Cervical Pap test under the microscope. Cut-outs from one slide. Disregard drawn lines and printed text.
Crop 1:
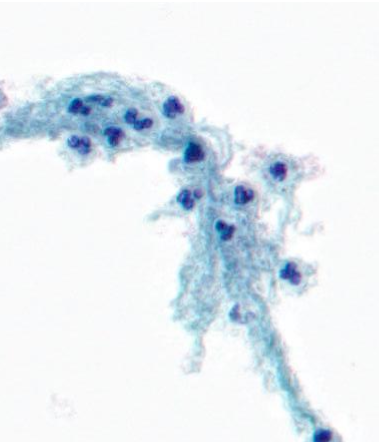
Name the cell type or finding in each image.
Read as polymorphonuclear neutrophil(s).
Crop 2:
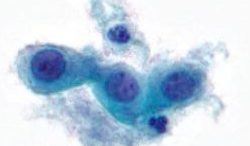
This shows ASC-H.
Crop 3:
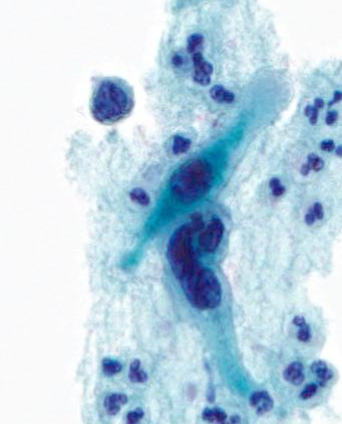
Squamous cell carcinoma (SCC). Category: epithelial cell abnormality, squamous.
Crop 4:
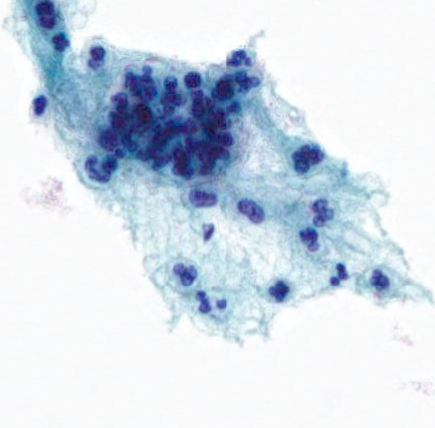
Polymorphonuclear neutrophil(s).
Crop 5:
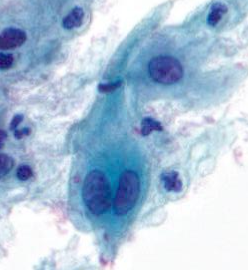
Seen here: squamous metaplasia (category: non-neoplastic finding).
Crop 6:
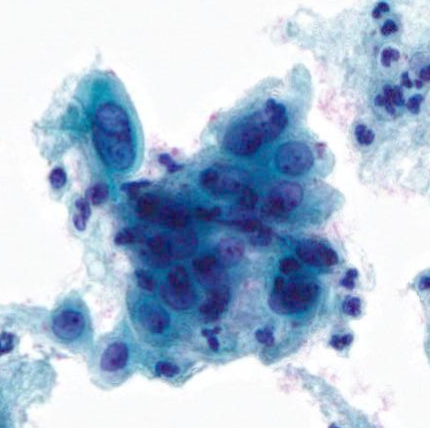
ASC-H. Category: epithelial cell abnormality, squamous.